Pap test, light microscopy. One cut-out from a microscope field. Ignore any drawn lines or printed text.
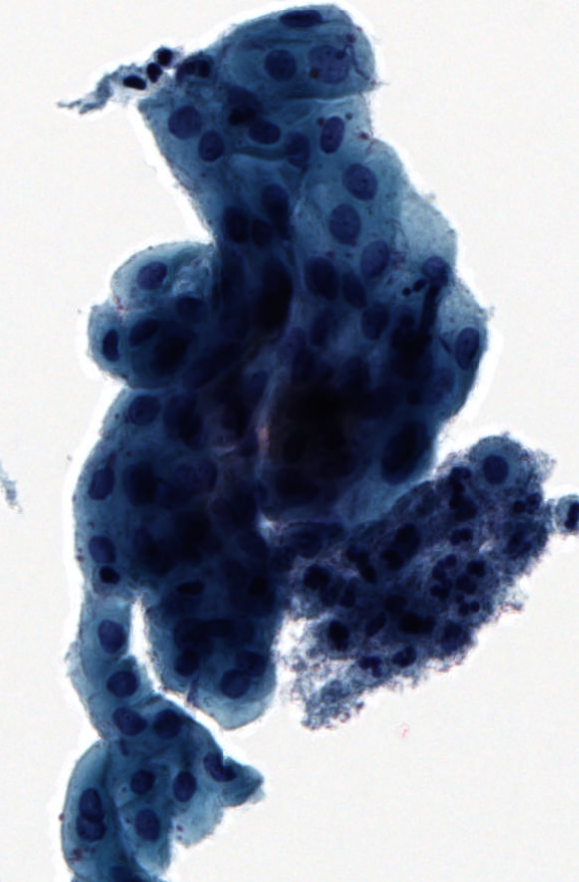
Parabasal cell(s). Category: normal cellular component.